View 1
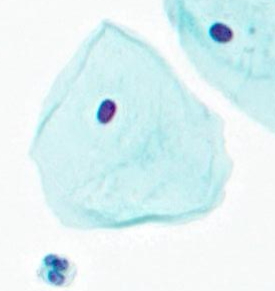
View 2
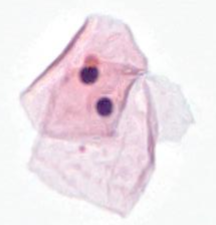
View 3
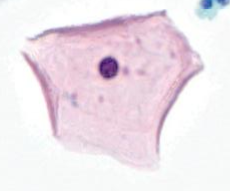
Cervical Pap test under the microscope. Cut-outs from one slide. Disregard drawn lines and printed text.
View 1: superficial squamous cell(s)
View 2: superficial squamous cell(s)
View 3: superficial squamous cell(s)